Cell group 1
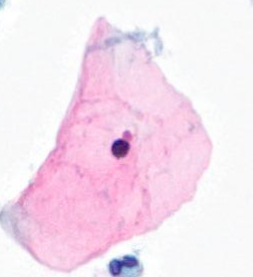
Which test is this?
Pap test, light microscopy.
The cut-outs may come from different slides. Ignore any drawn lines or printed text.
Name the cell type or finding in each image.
Superficial squamous cell(s).
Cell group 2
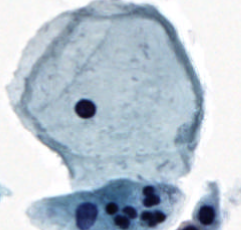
Interpretation: superficial squamous cell(s).